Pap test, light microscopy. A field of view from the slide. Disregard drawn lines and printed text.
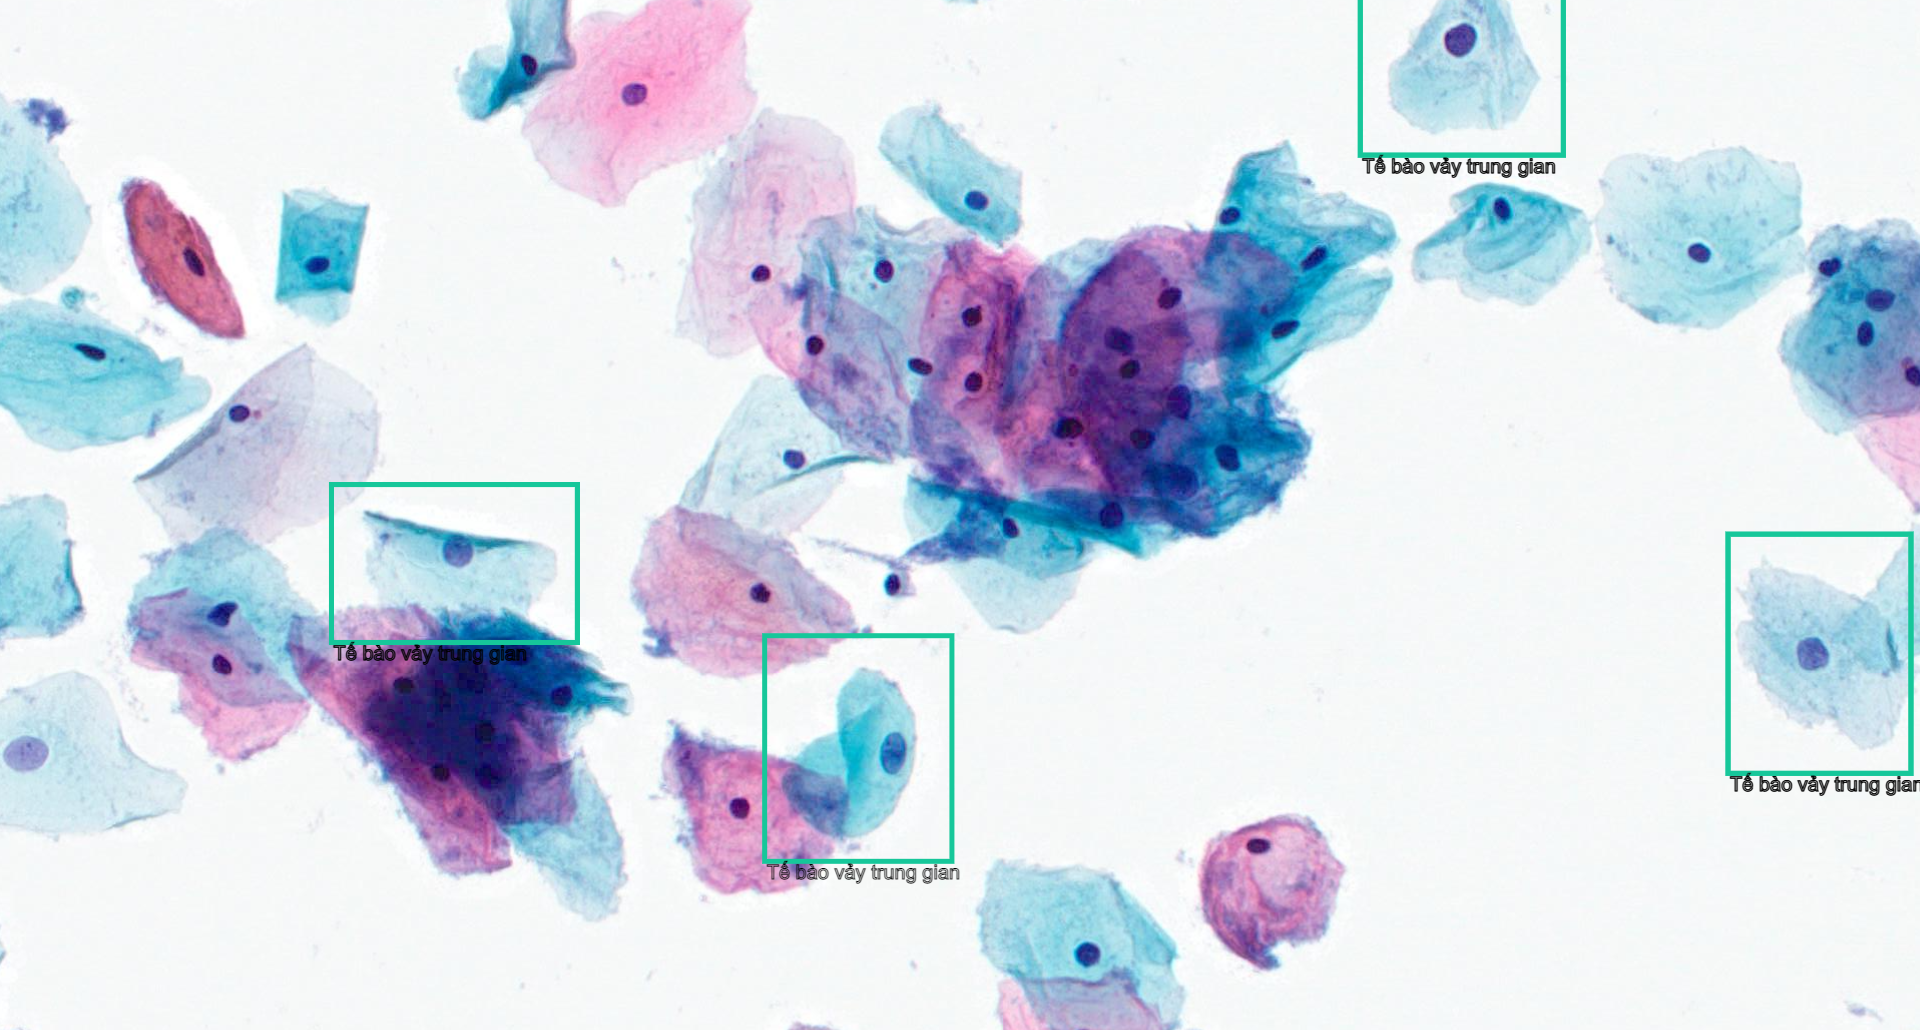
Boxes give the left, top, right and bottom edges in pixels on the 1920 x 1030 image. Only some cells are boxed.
1. Superficial squamous cell(s): left=72, top=130, right=401, bottom=358
2. Intermediate squamous cell(s): left=331, top=485, right=577, bottom=642
3. Superficial squamous cell(s): left=507, top=0, right=792, bottom=207
4. Intermediate squamous cell(s): left=765, top=636, right=952, bottom=861
5. Superficial squamous cell(s): left=853, top=87, right=1056, bottom=259
6. Superficial squamous cell(s): left=1173, top=764, right=1365, bottom=976
7. Intermediate squamous cell(s): left=1360, top=0, right=1563, bottom=155
8. Superficial squamous cell(s): left=1572, top=112, right=1830, bottom=358
9. Intermediate squamous cell(s): left=1728, top=534, right=1911, bottom=773